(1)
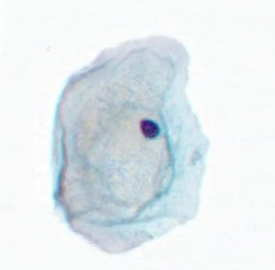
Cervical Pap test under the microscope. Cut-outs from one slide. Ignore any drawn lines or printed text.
The finding here is superficial squamous cell(s).
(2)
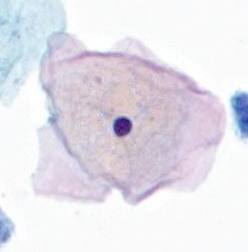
Superficial squamous cell(s).
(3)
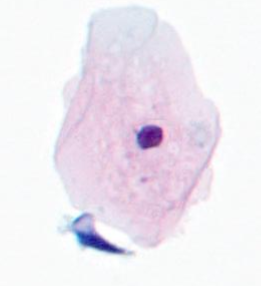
Interpretation: superficial squamous cell(s).